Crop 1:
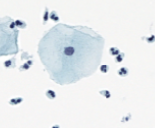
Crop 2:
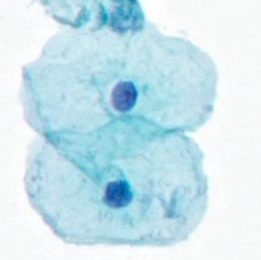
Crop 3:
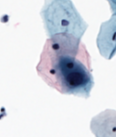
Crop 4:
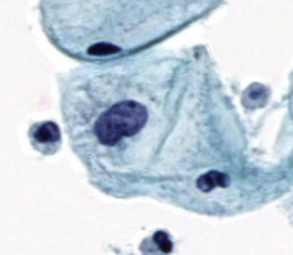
Pap test, light microscopy.
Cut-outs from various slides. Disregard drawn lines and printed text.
Crop 1: intermediate squamous cell(s)
Crop 2: intermediate squamous cell(s)
Crop 3: ASC-US
Crop 4: intermediate squamous cell(s)